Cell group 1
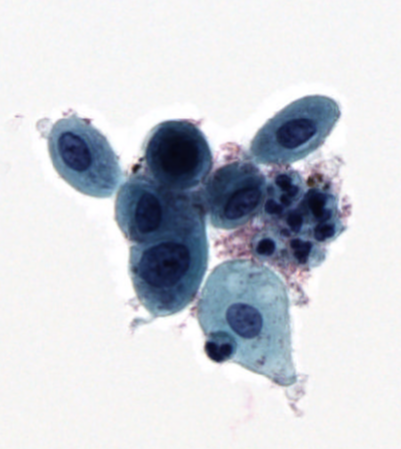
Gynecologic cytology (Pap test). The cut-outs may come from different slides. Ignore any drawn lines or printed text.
Finding: parabasal cell(s)
Category: normal cellular component
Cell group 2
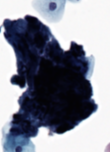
Finding: endocervical cell(s)
Category: normal cellular component
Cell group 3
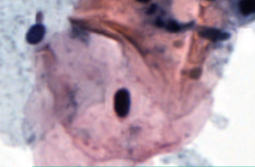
Finding: superficial squamous cell(s)
Category: normal cellular component
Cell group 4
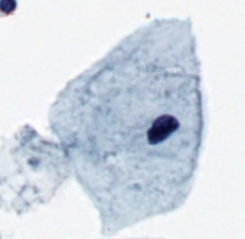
Finding: superficial squamous cell(s)
Category: normal cellular component
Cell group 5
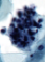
Finding: neutrophil(s)